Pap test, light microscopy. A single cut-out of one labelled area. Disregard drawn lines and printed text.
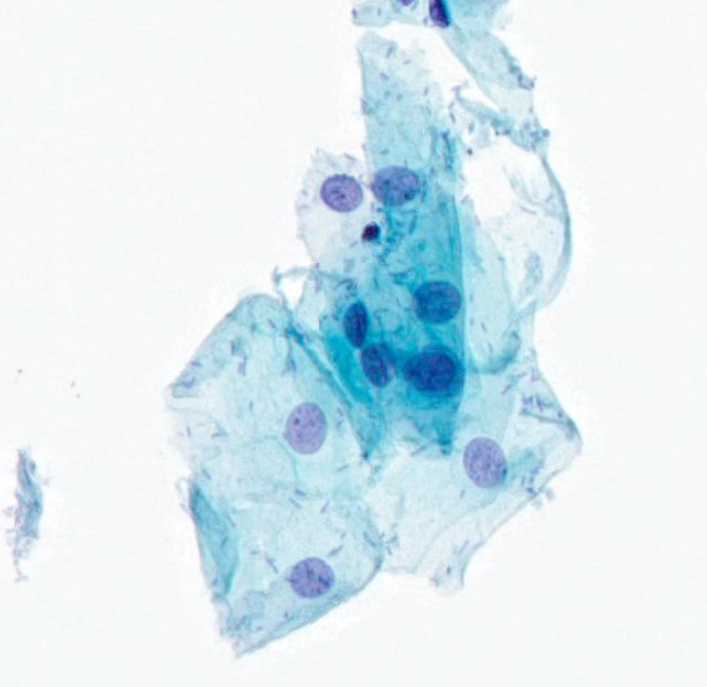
The finding here is intermediate squamous cell(s).